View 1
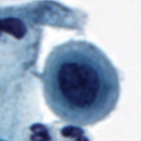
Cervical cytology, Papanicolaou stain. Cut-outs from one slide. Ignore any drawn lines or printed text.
Seen here: squamous metaplasia (category: non-neoplastic finding).
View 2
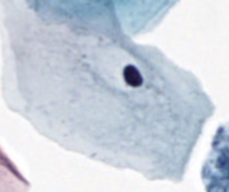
Interpretation: intermediate squamous cell(s).
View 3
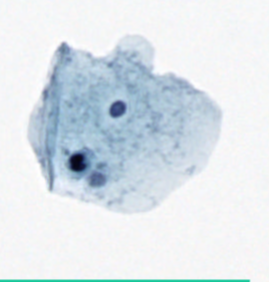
Seen here: superficial squamous cell(s) (category: normal cellular component).
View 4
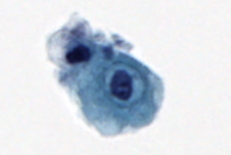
Squamous metaplasia. Category: non-neoplastic finding.